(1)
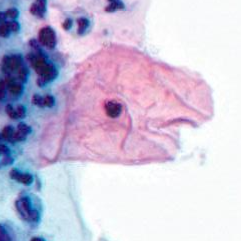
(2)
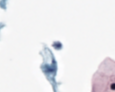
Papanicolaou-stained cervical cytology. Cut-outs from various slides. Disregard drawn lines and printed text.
{"image_1": "superficial squamous cell(s)", "image_2": "Trichomonas vaginalis"}